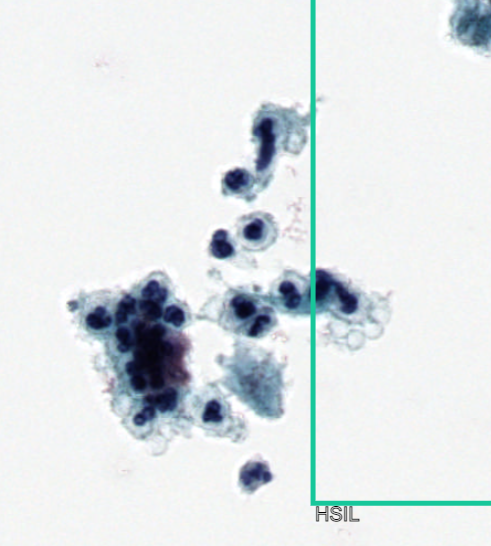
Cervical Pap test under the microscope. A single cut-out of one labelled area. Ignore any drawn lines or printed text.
This shows polymorphonuclear neutrophil(s).